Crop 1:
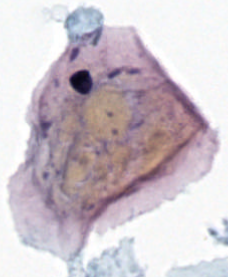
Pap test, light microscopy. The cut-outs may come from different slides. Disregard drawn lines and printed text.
Superficial squamous cell(s).
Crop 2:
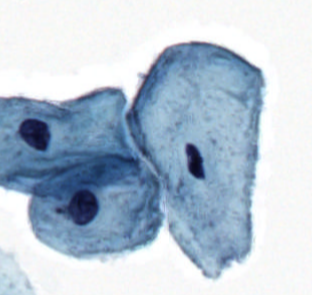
Intermediate squamous cell(s). Category: normal cellular component.
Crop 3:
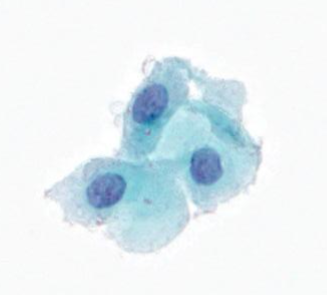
Squamous metaplasia. Category: non-neoplastic finding.
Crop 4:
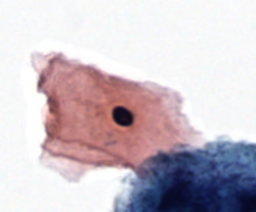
Seen here: superficial squamous cell(s) (category: normal cellular component).
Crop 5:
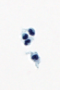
Interpretation: polymorphonuclear neutrophil(s).